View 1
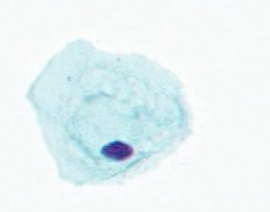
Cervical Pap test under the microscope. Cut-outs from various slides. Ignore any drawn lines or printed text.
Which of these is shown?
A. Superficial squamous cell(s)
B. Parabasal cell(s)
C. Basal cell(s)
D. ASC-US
A. Superficial squamous cell(s)
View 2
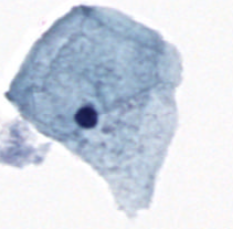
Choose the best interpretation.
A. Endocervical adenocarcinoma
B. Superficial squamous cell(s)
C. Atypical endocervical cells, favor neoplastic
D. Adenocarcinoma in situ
B. Superficial squamous cell(s)
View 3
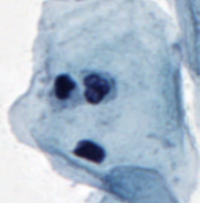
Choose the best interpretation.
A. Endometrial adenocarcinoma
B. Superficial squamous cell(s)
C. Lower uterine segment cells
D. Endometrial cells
B. Superficial squamous cell(s)